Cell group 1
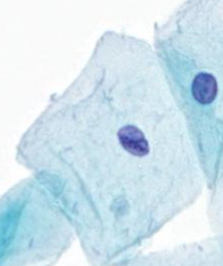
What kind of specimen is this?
Cervical cytology, Papanicolaou stain.
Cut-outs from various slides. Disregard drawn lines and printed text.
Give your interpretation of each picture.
Interpretation: intermediate squamous cell(s).
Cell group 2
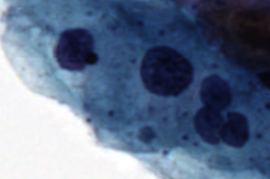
This shows atypical squamous cells of undetermined significance (ASC-US).
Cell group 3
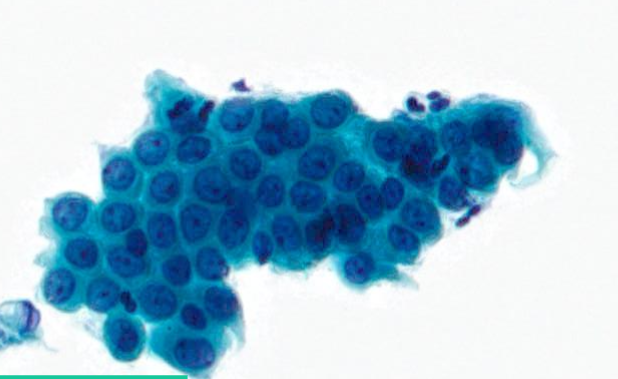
This shows endocervical glandular cell(s).
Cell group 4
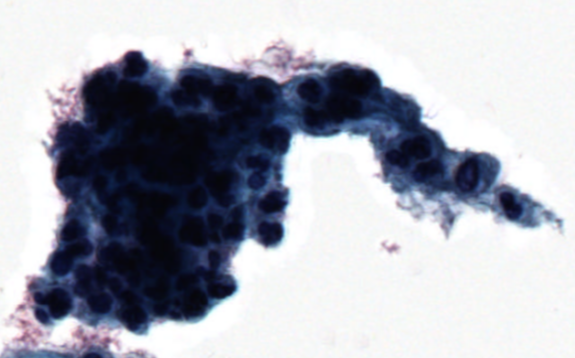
This shows polymorphonuclear neutrophil(s).